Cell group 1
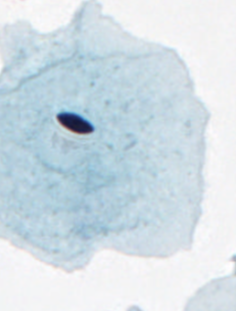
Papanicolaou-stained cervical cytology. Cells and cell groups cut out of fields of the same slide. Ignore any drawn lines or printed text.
{"finding": "superficial squamous cell(s)", "category": "normal cellular component"}
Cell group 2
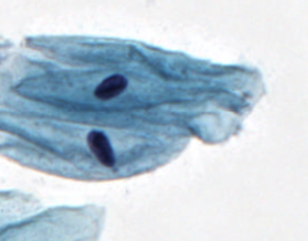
{"finding": "superficial squamous cell(s)", "category": "normal cellular component"}
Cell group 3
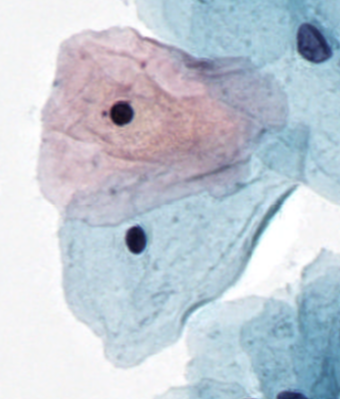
{"finding": "superficial squamous cell(s)", "category": "normal cellular component"}